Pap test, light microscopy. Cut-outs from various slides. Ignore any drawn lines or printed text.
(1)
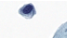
Read as HSIL.
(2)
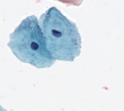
Interpretation: intermediate squamous cell(s).